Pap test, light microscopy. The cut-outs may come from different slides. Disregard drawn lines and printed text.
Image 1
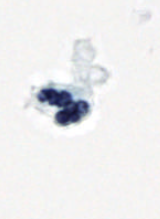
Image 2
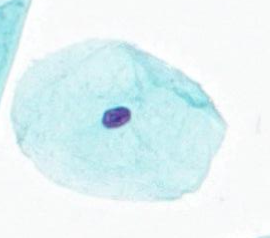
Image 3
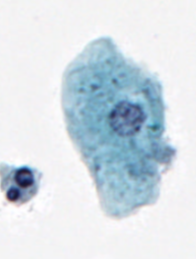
Image 1: neutrophil(s)
Image 2: intermediate squamous cell(s)
Image 3: intermediate squamous cell(s)